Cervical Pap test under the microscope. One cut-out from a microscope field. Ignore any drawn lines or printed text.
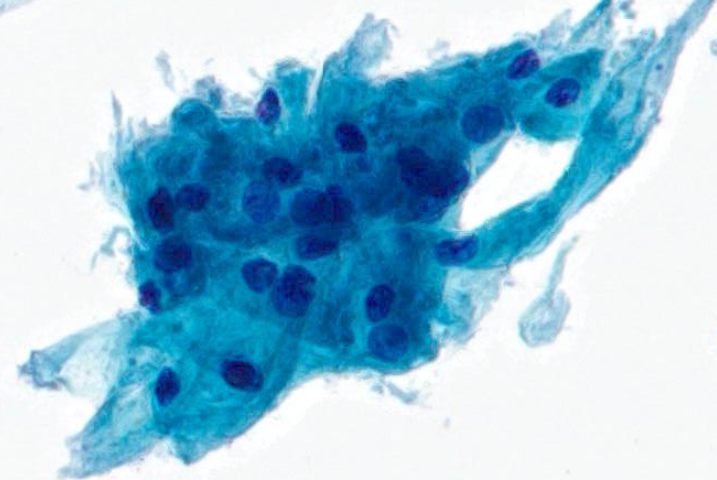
Finding: intermediate squamous cell(s)
Category: normal cellular component